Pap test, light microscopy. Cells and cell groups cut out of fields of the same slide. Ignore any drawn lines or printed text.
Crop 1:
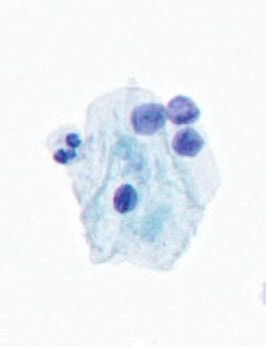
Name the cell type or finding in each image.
Interpretation: superficial squamous cell(s).
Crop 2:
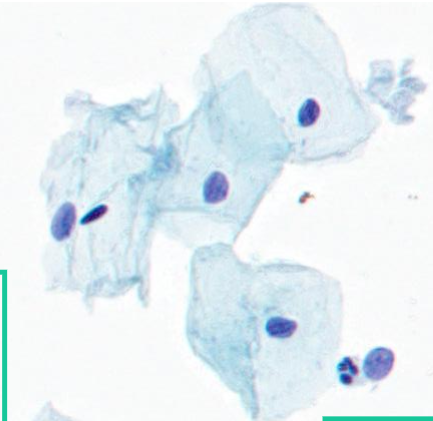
Seen here: intermediate squamous cell(s) (category: normal cellular component).
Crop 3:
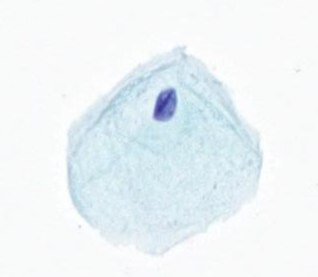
This shows intermediate squamous cell(s).